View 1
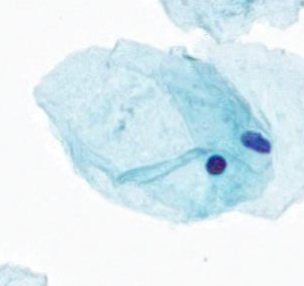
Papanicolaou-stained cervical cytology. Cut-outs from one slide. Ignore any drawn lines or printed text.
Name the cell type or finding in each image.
Superficial squamous cell(s).
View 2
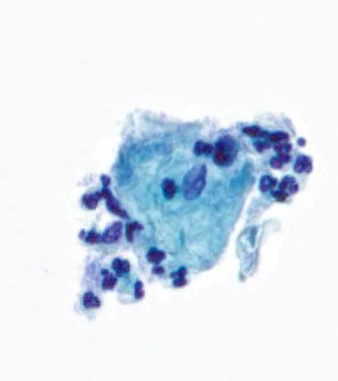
Intermediate squamous cell(s). Category: normal cellular component.
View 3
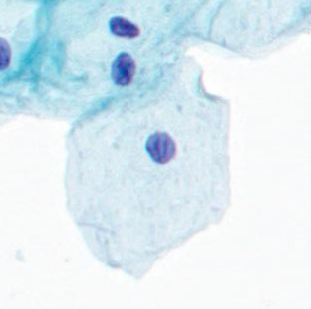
This shows intermediate squamous cell(s).
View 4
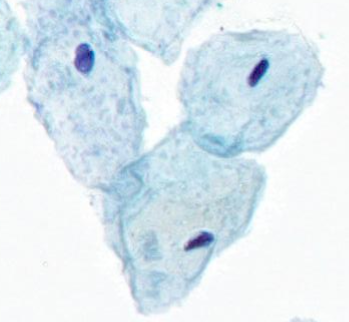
Superficial squamous cell(s). Category: normal cellular component.